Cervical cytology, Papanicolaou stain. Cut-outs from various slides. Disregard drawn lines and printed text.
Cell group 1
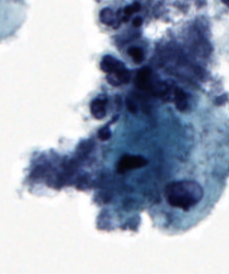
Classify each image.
Read as Gardnerella vaginalis.
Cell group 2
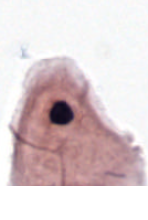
Seen here: superficial squamous cell(s) (category: normal cellular component).
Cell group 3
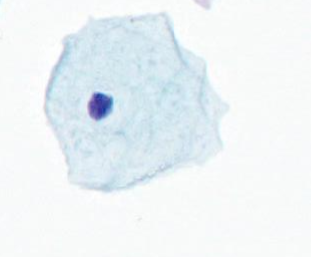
Seen here: intermediate squamous cell(s) (category: normal cellular component).
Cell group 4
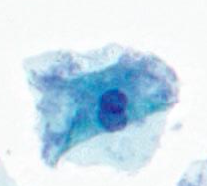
Gardnerella vaginalis.
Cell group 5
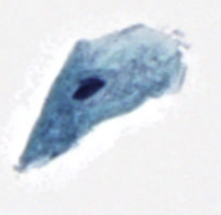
Interpretation: superficial squamous cell(s).
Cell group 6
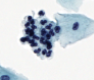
Read as polymorphonuclear neutrophil(s).